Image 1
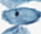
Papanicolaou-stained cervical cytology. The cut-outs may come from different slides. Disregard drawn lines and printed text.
Pregnancy-associated change. Category: non-neoplastic finding.
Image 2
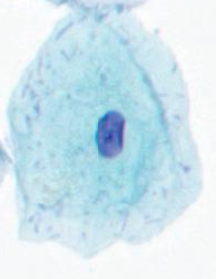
Intermediate squamous cell(s).
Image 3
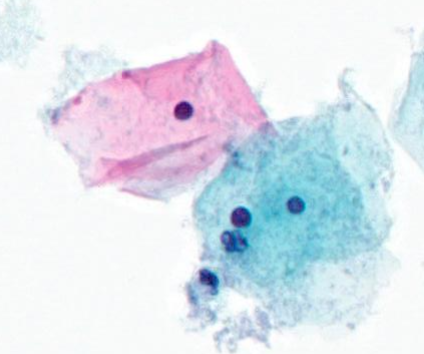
Superficial squamous cell(s).
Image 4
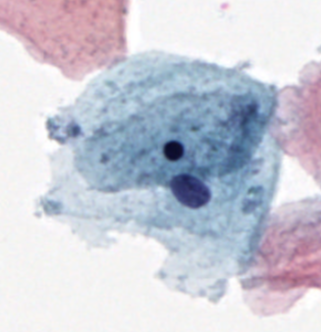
This shows shift in flora suggestive of bacterial vaginosis.
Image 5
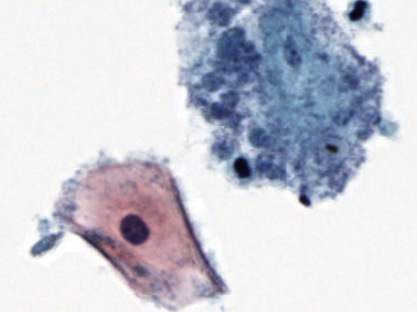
Read as shift in flora suggestive of bacterial vaginosis.